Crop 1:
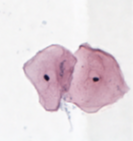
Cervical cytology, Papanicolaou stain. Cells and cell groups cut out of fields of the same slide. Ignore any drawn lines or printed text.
Superficial squamous cell(s).
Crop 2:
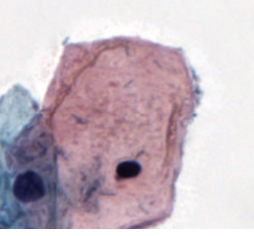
The finding here is superficial squamous cell(s).
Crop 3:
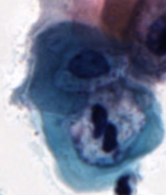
Seen here: LSIL (category: epithelial cell abnormality, squamous).
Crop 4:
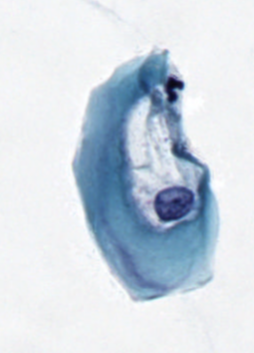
LSIL. Category: epithelial cell abnormality, squamous.
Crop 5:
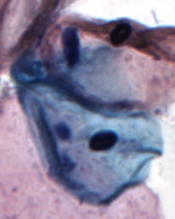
Interpretation: intermediate squamous cell(s).